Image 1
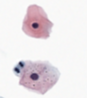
Cervical Pap test under the microscope.
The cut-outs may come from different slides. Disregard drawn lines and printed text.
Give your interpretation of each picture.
The finding here is superficial squamous cell(s).
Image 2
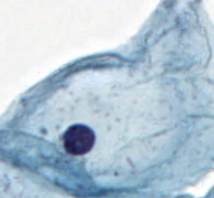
The finding here is intermediate squamous cell(s).
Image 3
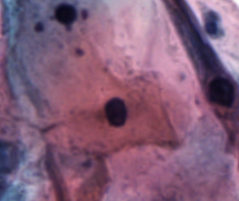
Read as superficial squamous cell(s).
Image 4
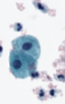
Seen here: parabasal cell(s) (category: normal cellular component).